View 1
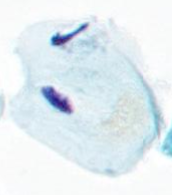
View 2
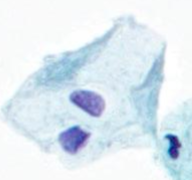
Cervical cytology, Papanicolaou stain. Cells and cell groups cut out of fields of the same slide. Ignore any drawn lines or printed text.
View 1: intermediate squamous cell(s)
View 2: intermediate squamous cell(s)